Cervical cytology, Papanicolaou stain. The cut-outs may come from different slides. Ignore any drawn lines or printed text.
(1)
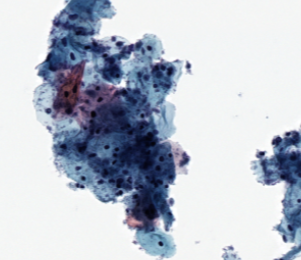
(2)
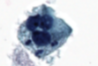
{"image_1": "Gardnerella vaginalis", "image_2": "atypical endocervical cells, NOS"}